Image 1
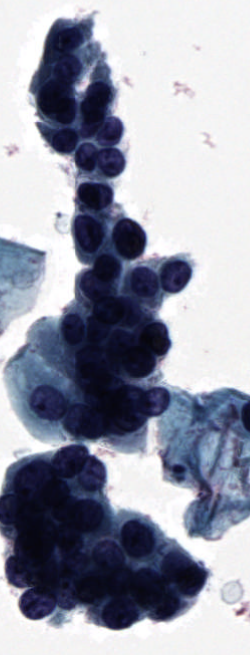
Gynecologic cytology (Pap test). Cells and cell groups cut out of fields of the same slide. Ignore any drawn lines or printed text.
Seen here: atypical glandular cells, not otherwise specified (AGC-NOS) (category: epithelial cell abnormality, glandular).
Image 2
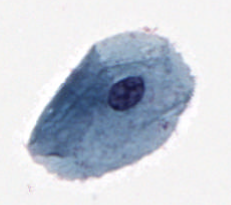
Seen here: intermediate squamous cell(s) (category: normal cellular component).
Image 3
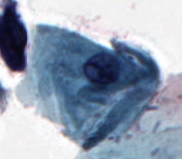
The finding here is intermediate squamous cell(s).
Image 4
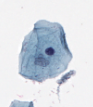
Interpretation: intermediate squamous cell(s).